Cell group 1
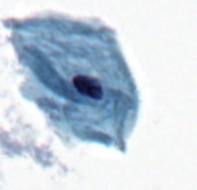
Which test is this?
Papanicolaou-stained cervical cytology.
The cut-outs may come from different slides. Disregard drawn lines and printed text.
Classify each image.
Intermediate squamous cell(s). Category: normal cellular component.
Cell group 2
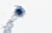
Interpretation: polymorphonuclear neutrophil(s).
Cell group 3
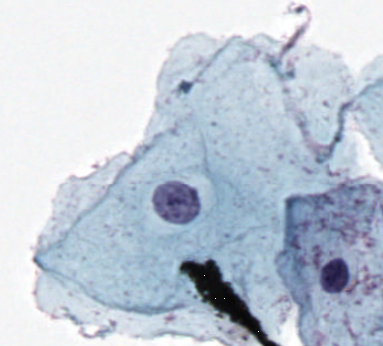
Read as intermediate squamous cell(s).
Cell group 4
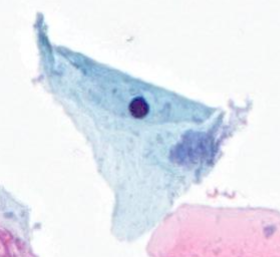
Seen here: superficial squamous cell(s) (category: normal cellular component).
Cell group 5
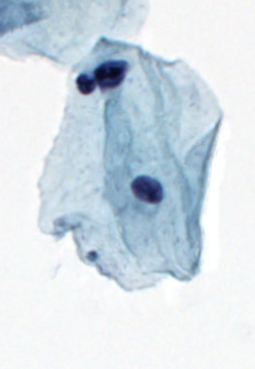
Intermediate squamous cell(s). Category: normal cellular component.